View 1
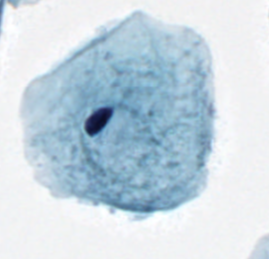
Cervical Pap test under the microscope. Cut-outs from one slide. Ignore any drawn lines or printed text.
Read as superficial squamous cell(s).
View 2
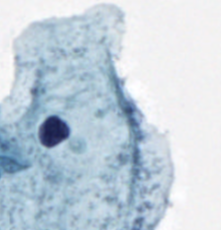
Seen here: superficial squamous cell(s) (category: normal cellular component).
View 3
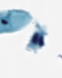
The finding here is endocervical cell(s).
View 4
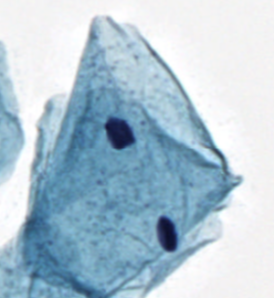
The finding here is intermediate squamous cell(s).